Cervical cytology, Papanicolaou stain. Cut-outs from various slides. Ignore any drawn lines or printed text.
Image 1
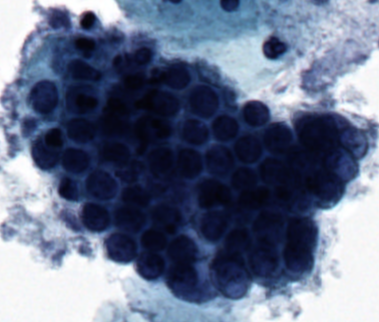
Interpretation: endometrial cells.
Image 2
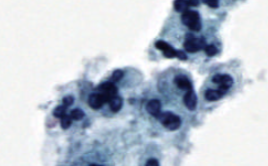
Polymorphonuclear neutrophil(s).
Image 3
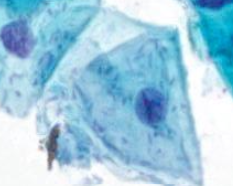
The finding here is intermediate squamous cell(s).